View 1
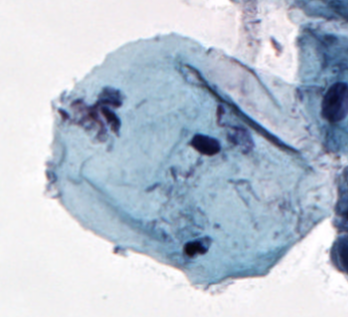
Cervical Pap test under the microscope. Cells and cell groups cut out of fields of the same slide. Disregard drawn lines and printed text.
Read as intermediate squamous cell(s).
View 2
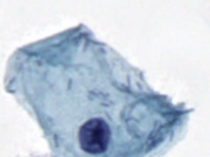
Intermediate squamous cell(s).
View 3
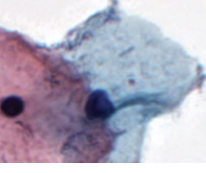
Interpretation: intermediate squamous cell(s).
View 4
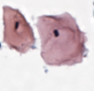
Read as superficial squamous cell(s).
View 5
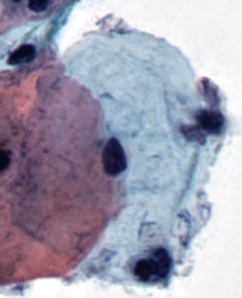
Read as intermediate squamous cell(s).